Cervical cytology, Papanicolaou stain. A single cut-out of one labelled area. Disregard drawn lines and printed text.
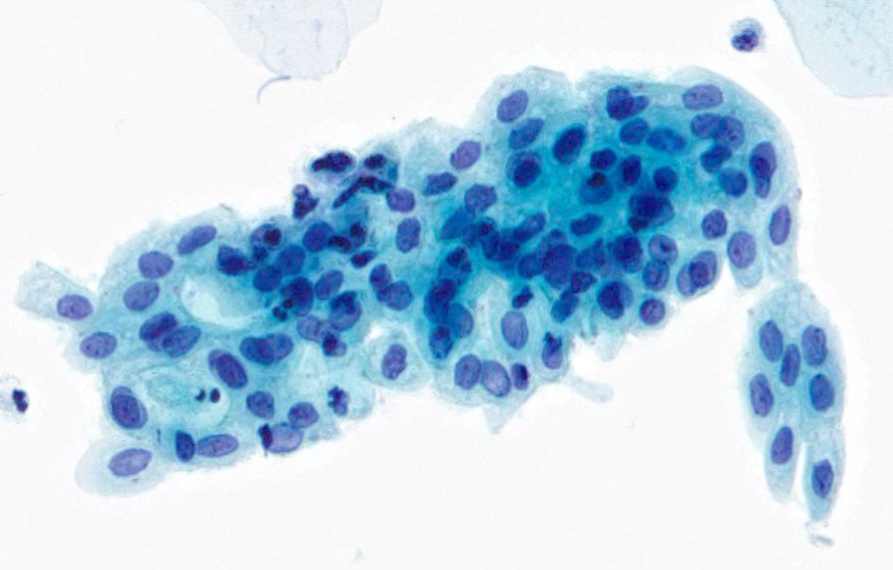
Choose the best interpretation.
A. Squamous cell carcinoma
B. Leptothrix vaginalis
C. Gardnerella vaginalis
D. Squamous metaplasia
D. Squamous metaplasia